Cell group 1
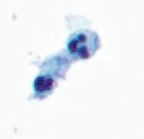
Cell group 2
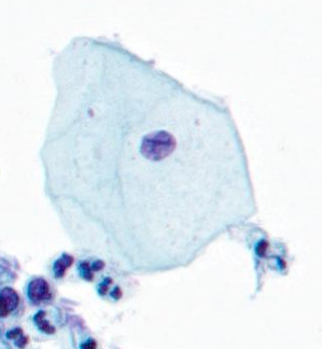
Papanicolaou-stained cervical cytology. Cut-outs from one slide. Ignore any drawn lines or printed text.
{"cell_group_1": "neutrophil(s)", "cell_group_2": "intermediate squamous cell(s)"}